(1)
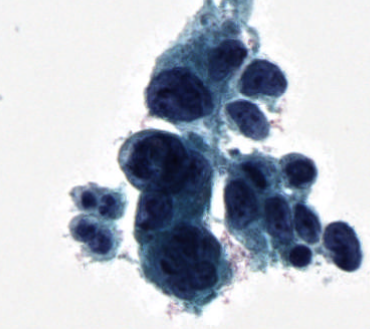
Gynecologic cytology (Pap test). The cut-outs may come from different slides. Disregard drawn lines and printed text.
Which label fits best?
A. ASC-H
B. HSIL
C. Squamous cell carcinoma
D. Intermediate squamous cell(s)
B. HSIL
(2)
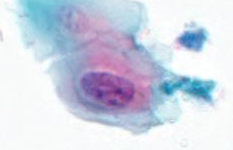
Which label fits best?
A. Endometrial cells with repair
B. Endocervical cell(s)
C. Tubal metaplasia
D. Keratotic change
D. Keratotic change